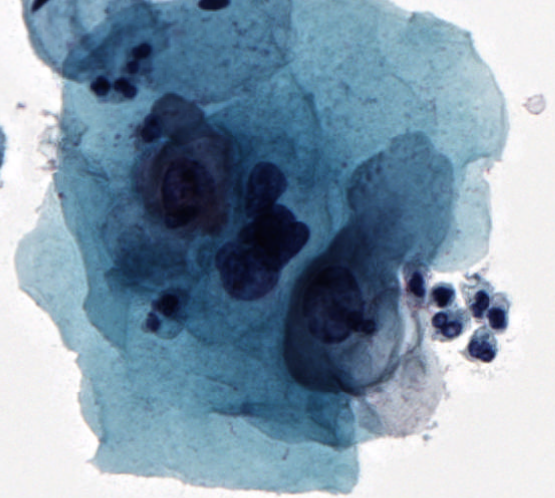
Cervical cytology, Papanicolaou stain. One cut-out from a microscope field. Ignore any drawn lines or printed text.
Seen here: low-grade squamous intraepithelial lesion (LSIL) (category: epithelial cell abnormality, squamous).